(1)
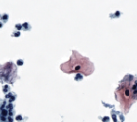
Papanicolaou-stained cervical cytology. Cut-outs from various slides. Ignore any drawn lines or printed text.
Interpretation: squamous cell(s) with a perinuclear halo.
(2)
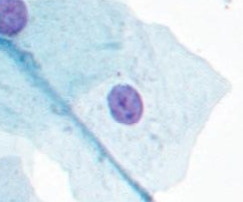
Interpretation: intermediate squamous cell(s).